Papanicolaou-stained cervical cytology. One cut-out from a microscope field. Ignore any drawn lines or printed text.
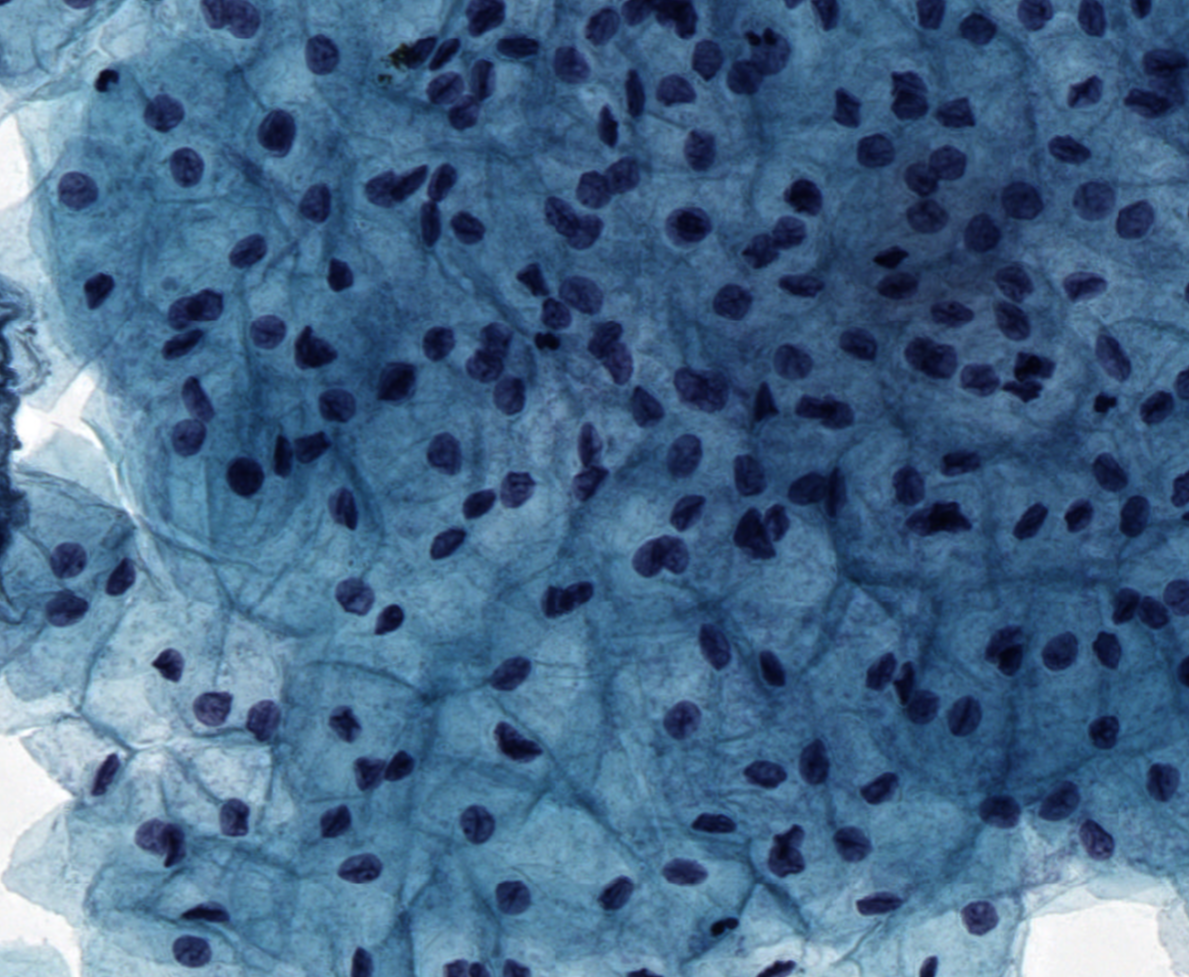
The finding here is intermediate squamous cell(s).